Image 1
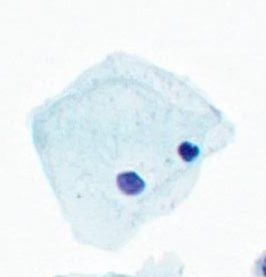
Gynecologic cytology (Pap test).
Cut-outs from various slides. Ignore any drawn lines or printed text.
Seen here: intermediate squamous cell(s) (category: normal cellular component).
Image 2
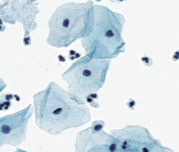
This shows intermediate squamous cell(s).
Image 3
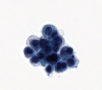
This shows HSIL.
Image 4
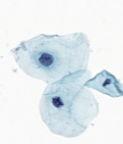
Interpretation: intermediate squamous cell(s).